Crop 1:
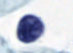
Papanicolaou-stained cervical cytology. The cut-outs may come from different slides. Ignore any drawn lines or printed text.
This shows lymphocyte(s).
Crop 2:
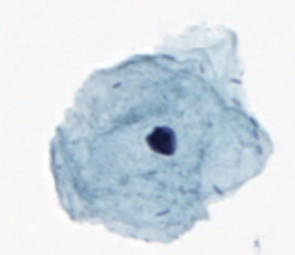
Interpretation: intermediate squamous cell(s).
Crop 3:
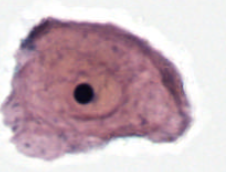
This shows superficial squamous cell(s).